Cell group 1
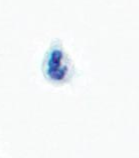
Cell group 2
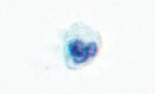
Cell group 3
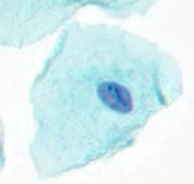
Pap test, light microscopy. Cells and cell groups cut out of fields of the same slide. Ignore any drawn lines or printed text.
Cell group 1: polymorphonuclear neutrophil(s)
Cell group 2: polymorphonuclear neutrophil(s)
Cell group 3: intermediate squamous cell(s)